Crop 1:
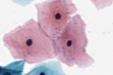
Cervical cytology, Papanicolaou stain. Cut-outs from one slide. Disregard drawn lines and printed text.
Superficial squamous cell(s).
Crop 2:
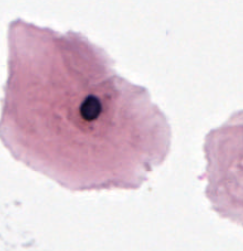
Superficial squamous cell(s).
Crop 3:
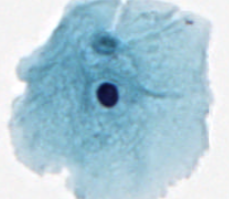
Interpretation: intermediate squamous cell(s).
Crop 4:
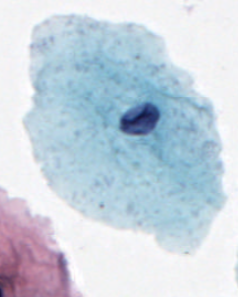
The finding here is intermediate squamous cell(s).
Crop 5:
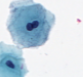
Intermediate squamous cell(s). Category: normal cellular component.